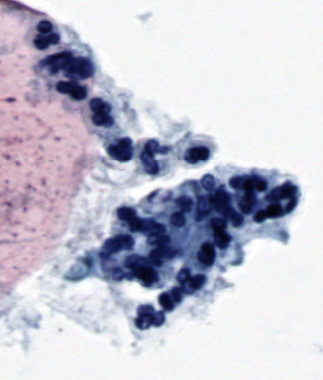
Cervical Pap test under the microscope.
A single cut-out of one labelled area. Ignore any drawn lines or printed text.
Neutrophil(s).